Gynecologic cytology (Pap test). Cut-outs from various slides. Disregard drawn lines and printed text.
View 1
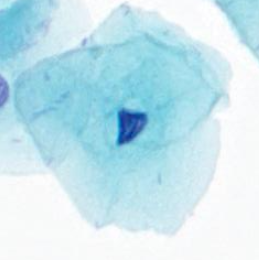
Seen here: superficial squamous cell(s) (category: normal cellular component).
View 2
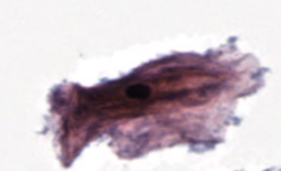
Superficial squamous cell(s). Category: normal cellular component.
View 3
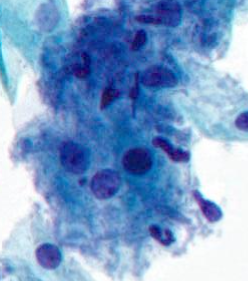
This shows shift in flora suggestive of bacterial vaginosis.
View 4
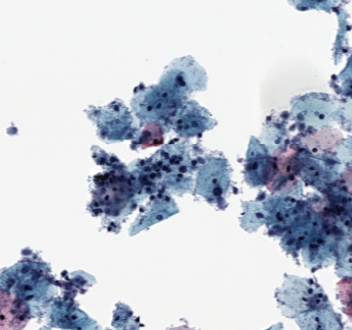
Read as shift in flora suggestive of bacterial vaginosis.
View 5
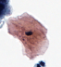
Interpretation: superficial squamous cell(s).
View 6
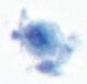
Seen here: Trichomonas vaginalis (category: organism).
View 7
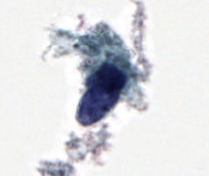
This shows high-grade squamous intraepithelial lesion (HSIL).
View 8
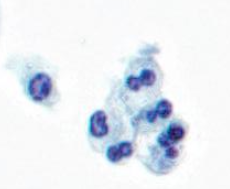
This shows polymorphonuclear neutrophil(s).